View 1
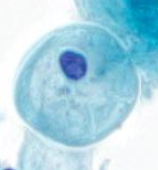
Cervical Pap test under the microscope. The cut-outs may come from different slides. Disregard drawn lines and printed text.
Read as intermediate squamous cell(s).
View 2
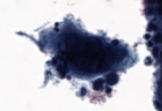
Read as HSV-infected cell(s).
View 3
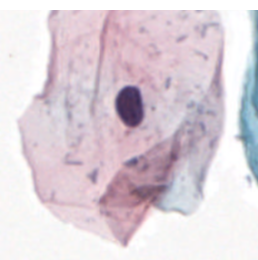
Superficial squamous cell(s).
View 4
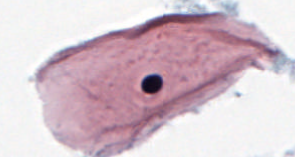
Superficial squamous cell(s).
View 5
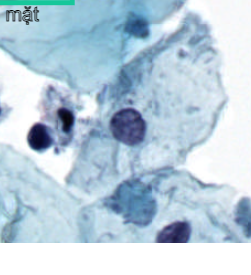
The finding here is intermediate squamous cell(s).